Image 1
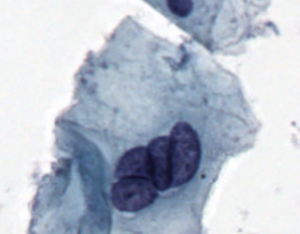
Papanicolaou-stained cervical cytology.
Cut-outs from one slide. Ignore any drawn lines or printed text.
This shows atypical squamous cells of undetermined significance (ASC-US).
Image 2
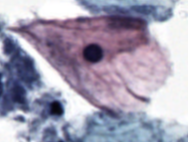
Superficial squamous cell(s).
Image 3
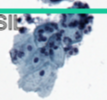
Squamous cell(s) with repair. Category: non-neoplastic finding.
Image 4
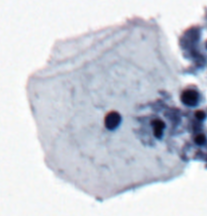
This shows superficial squamous cell(s).
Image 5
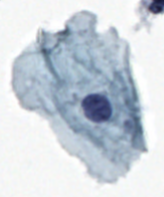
Intermediate squamous cell(s).